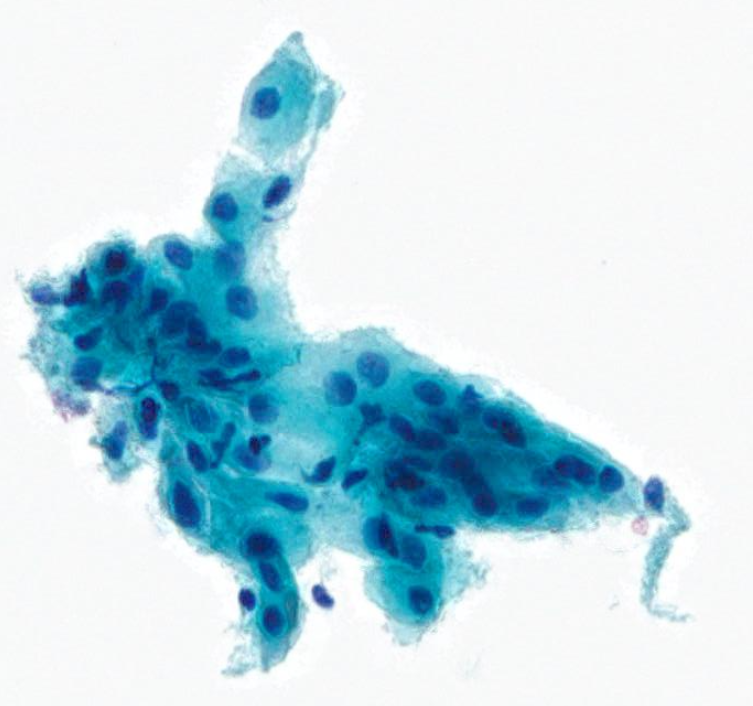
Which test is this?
Gynecologic cytology (Pap test).
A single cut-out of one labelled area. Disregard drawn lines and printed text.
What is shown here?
Squamous metaplasia.